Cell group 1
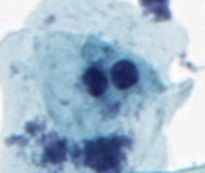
Cervical Pap test under the microscope.
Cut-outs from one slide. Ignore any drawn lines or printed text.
Superficial squamous cell(s). Category: normal cellular component.
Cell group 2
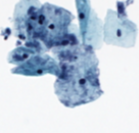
Shift in flora suggestive of bacterial vaginosis.
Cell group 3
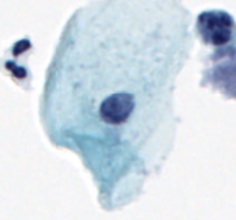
Intermediate squamous cell(s).
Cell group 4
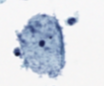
Shift in flora suggestive of bacterial vaginosis. Category: organism.
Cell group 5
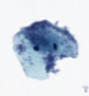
Interpretation: shift in flora suggestive of bacterial vaginosis.
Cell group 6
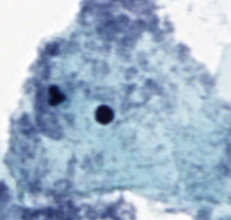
This shows shift in flora suggestive of bacterial vaginosis.
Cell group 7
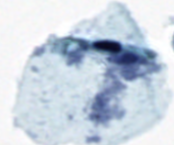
Seen here: shift in flora suggestive of bacterial vaginosis (category: organism).
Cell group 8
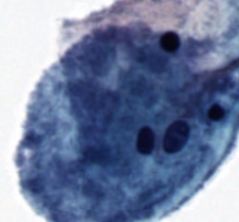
Seen here: shift in flora suggestive of bacterial vaginosis (category: organism).